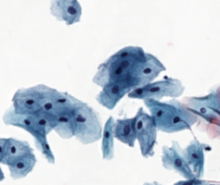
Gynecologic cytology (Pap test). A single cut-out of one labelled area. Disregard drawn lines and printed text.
Read as intermediate squamous cell(s).